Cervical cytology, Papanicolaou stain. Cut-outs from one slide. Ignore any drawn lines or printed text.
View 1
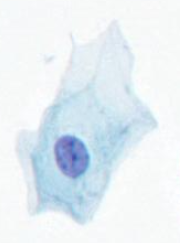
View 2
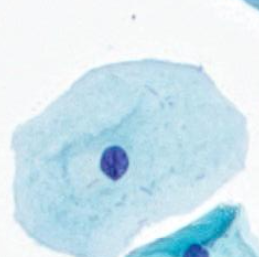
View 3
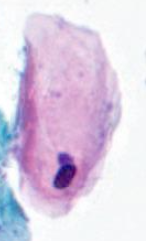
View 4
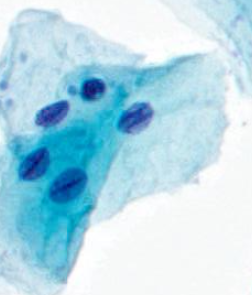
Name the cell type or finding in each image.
View 1: intermediate squamous cell(s)
View 2: intermediate squamous cell(s)
View 3: superficial squamous cell(s)
View 4: intermediate squamous cell(s)